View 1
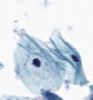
Gynecologic cytology (Pap test).
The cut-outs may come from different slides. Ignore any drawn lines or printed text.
Finding: intermediate squamous cell(s)
Category: normal cellular component
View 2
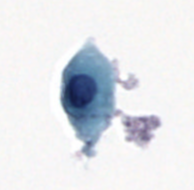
Finding: squamous metaplasia
Category: non-neoplastic finding